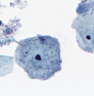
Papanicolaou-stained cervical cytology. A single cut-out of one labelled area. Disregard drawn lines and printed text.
{"finding": "Gardnerella vaginalis", "category": "organism"}